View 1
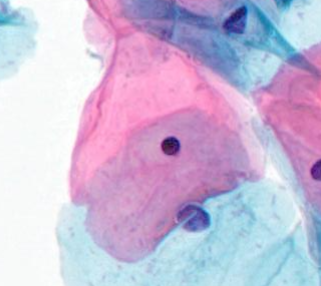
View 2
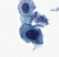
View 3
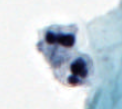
Cervical Pap test under the microscope.
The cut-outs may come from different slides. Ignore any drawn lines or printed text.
View 1: superficial squamous cell(s)
View 2: atypical squamous cells, cannot exclude HSIL (ASC-H)
View 3: neutrophil(s)